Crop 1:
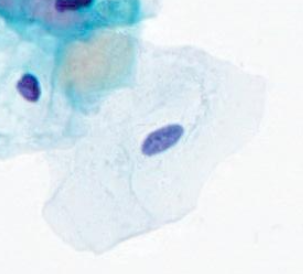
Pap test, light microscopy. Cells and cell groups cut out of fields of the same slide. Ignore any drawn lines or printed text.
This shows intermediate squamous cell(s).
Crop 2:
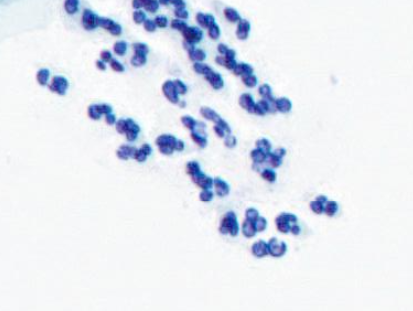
Interpretation: polymorphonuclear neutrophil(s).
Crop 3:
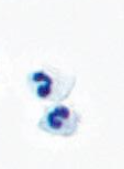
Polymorphonuclear neutrophil(s).
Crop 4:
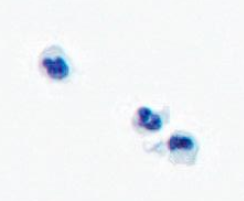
Read as polymorphonuclear neutrophil(s).
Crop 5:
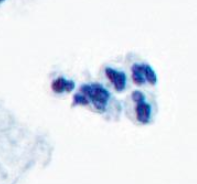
Polymorphonuclear neutrophil(s).
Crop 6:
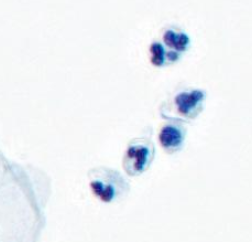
The finding here is polymorphonuclear neutrophil(s).